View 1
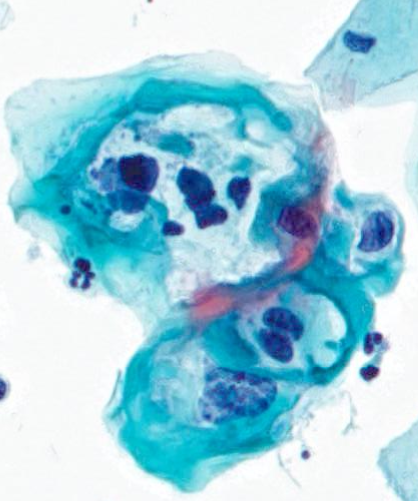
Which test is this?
Cervical Pap test under the microscope.
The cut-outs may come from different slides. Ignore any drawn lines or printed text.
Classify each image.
Read as low-grade squamous intraepithelial lesion (LSIL).
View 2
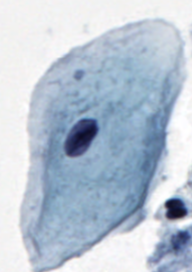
Read as intermediate squamous cell(s).
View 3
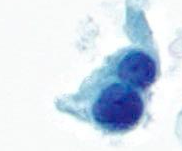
Atypical glandular cells, NOS. Category: epithelial cell abnormality, glandular.
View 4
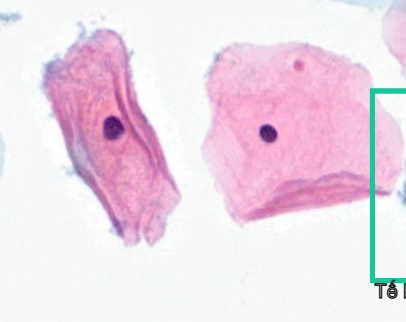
Seen here: superficial squamous cell(s) (category: normal cellular component).